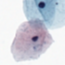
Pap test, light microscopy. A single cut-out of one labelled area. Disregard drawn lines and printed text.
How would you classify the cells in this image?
Read as superficial squamous cell(s).